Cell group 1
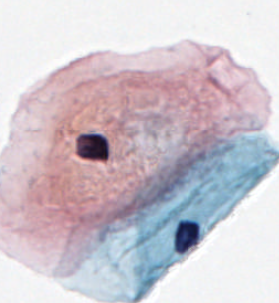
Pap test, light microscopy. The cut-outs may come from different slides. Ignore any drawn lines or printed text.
Superficial squamous cell(s). Category: normal cellular component.
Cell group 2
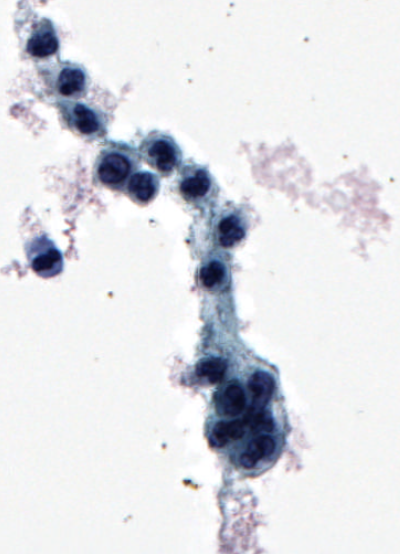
Interpretation: polymorphonuclear neutrophil(s).
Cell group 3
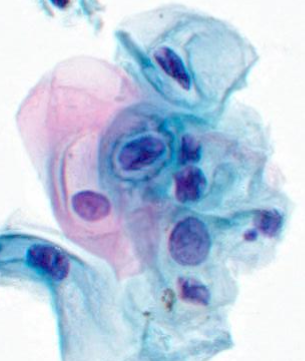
LSIL.